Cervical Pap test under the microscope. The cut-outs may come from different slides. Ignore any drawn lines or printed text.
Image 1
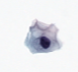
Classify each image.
Atypical squamous cells of undetermined significance (ASC-US).
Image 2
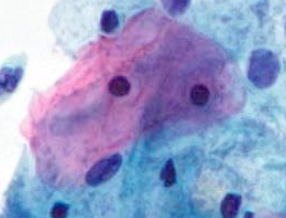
Superficial squamous cell(s).